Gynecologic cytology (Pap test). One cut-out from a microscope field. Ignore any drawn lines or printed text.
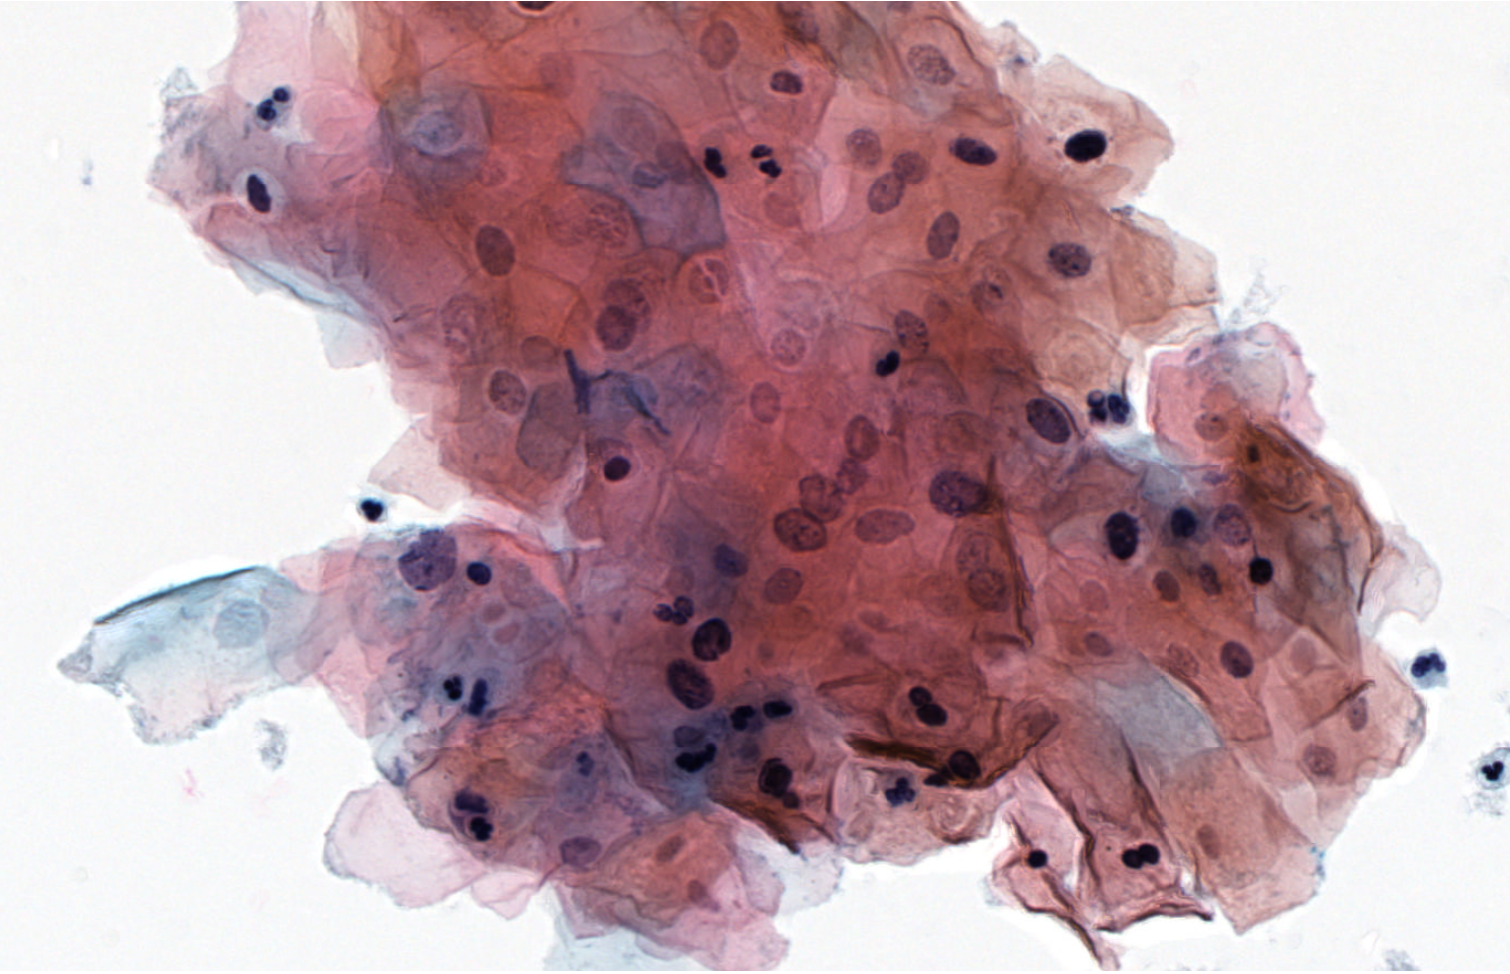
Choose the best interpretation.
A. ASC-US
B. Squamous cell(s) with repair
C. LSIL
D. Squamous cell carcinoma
A. ASC-US